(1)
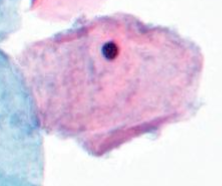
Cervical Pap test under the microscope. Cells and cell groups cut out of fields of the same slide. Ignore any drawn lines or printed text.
{"finding": "superficial squamous cell(s)", "category": "normal cellular component"}
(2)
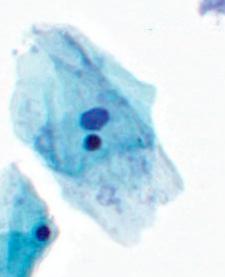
{"finding": "intermediate squamous cell(s)", "category": "normal cellular component"}
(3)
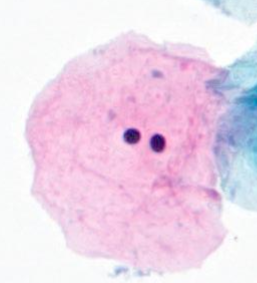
{"finding": "superficial squamous cell(s)", "category": "normal cellular component"}
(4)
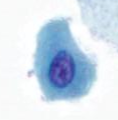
{"finding": "parabasal cell(s)", "category": "normal cellular component"}
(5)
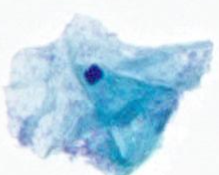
{"finding": "Gardnerella vaginalis", "category": "organism"}
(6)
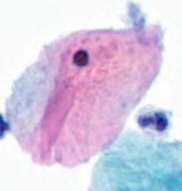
{"finding": "superficial squamous cell(s)", "category": "normal cellular component"}